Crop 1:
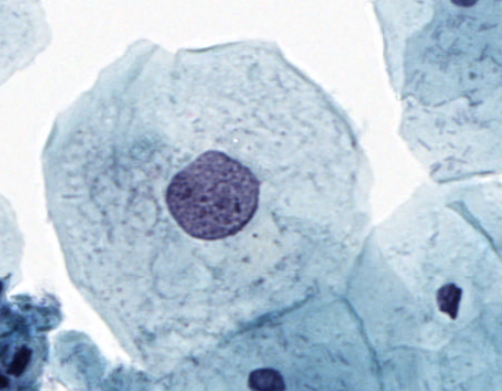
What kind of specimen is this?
Papanicolaou-stained cervical cytology.
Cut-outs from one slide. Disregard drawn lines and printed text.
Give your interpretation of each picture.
LSIL. Category: epithelial cell abnormality, squamous.
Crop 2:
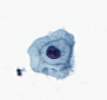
The finding here is atypical squamous cells of undetermined significance (ASC-US).
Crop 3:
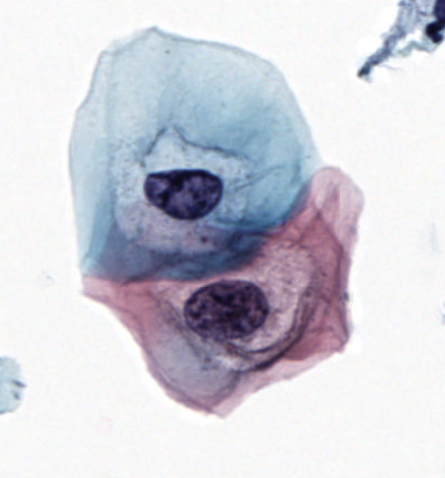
LSIL.
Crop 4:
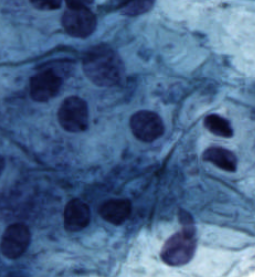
Read as intermediate squamous cell(s).
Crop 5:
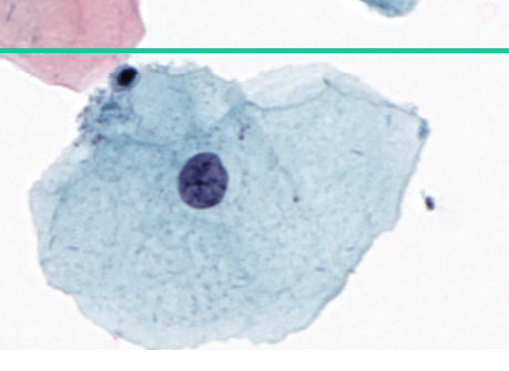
Intermediate squamous cell(s). Category: normal cellular component.
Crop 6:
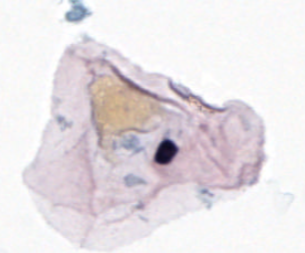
Read as superficial squamous cell(s).